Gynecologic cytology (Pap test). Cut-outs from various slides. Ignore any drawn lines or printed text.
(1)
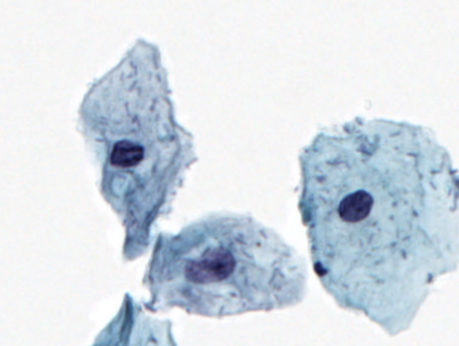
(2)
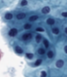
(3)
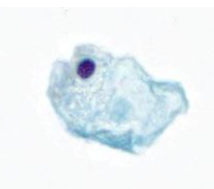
Image 1: intermediate squamous cell(s)
Image 2: squamous metaplasia
Image 3: superficial squamous cell(s)